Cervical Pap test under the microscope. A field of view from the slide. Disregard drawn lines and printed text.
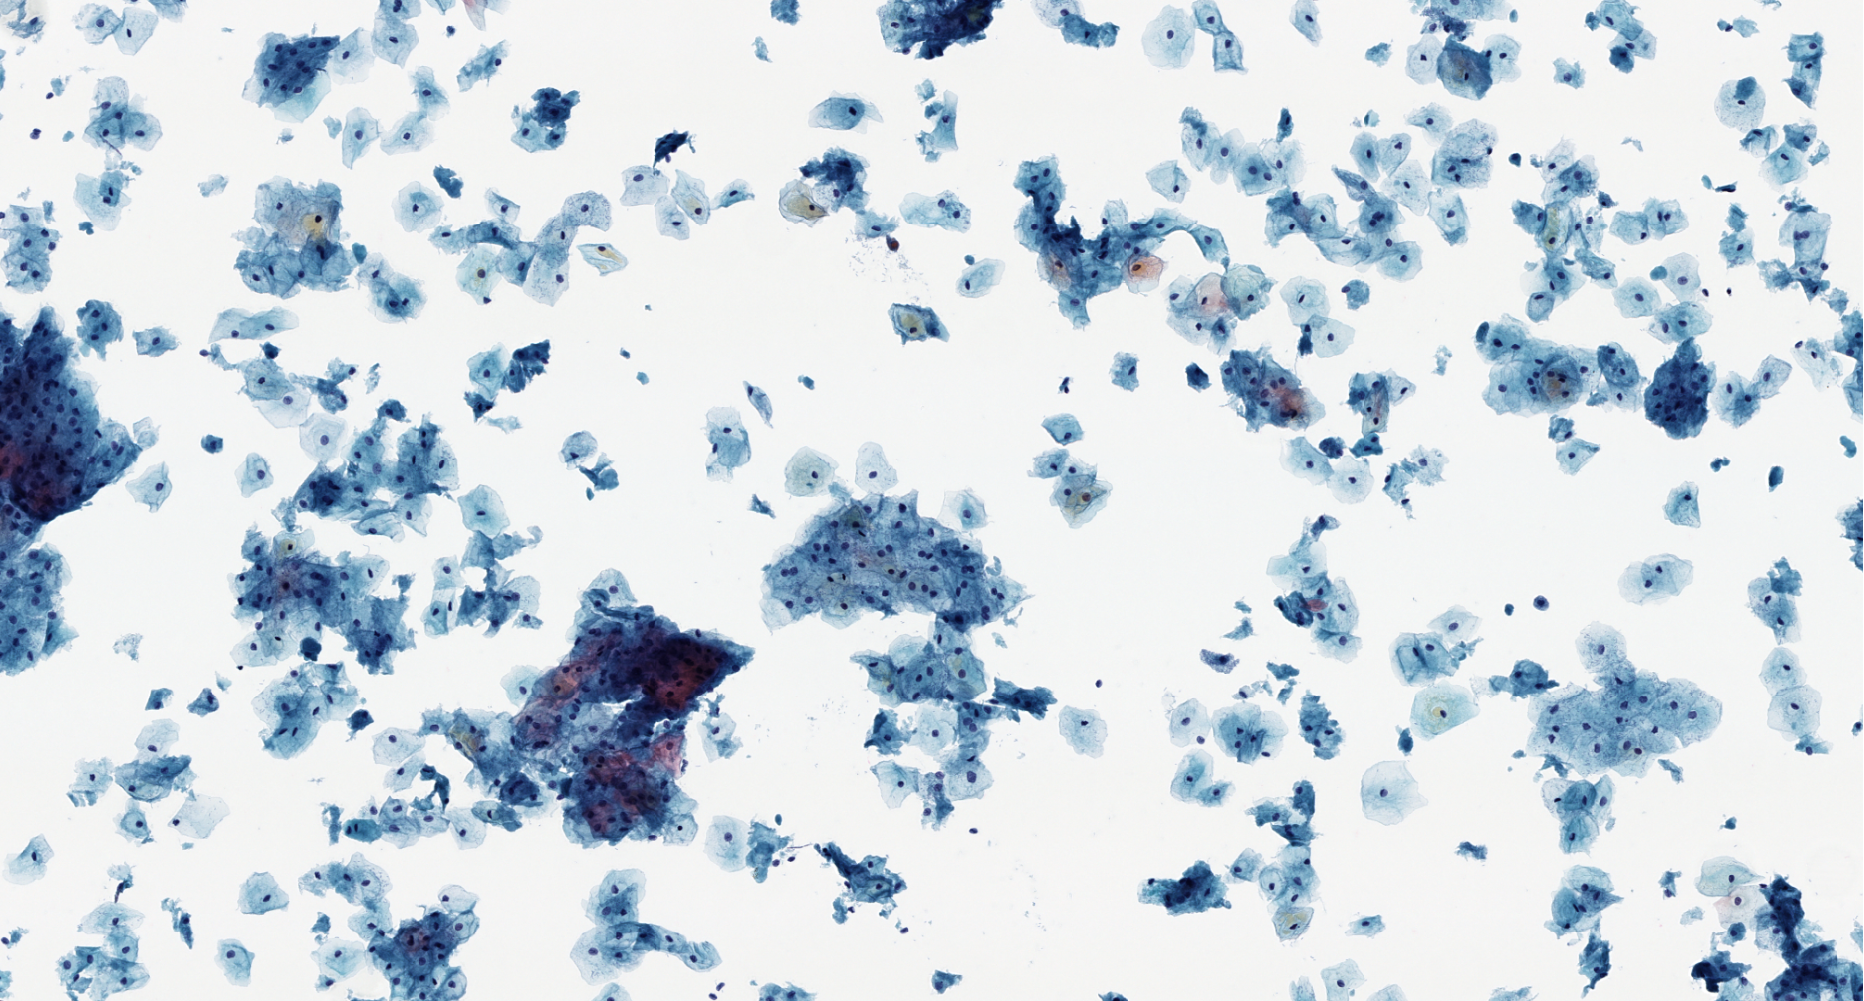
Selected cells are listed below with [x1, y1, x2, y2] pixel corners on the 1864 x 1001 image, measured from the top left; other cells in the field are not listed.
- [54, 78, 178, 206]: Candida spp.
- [776, 804, 834, 871]: Candida spp.
- [1355, 666, 1489, 834]: superficial squamous cell(s)